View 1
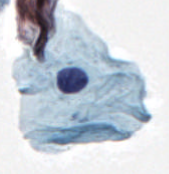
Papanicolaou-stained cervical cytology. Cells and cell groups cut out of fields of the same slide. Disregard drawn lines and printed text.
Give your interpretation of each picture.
Seen here: intermediate squamous cell(s) (category: normal cellular component).
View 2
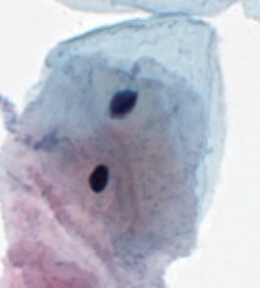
Intermediate squamous cell(s). Category: normal cellular component.
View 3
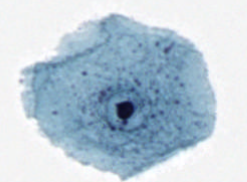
Superficial squamous cell(s). Category: normal cellular component.
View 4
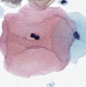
Superficial squamous cell(s).
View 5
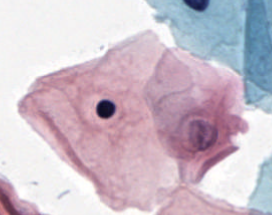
Interpretation: superficial squamous cell(s).
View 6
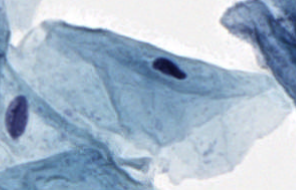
Interpretation: intermediate squamous cell(s).